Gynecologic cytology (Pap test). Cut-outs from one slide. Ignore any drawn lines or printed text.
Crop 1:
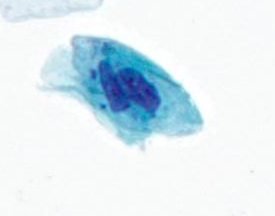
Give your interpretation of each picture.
Low-grade squamous intraepithelial lesion (LSIL). Category: epithelial cell abnormality, squamous.
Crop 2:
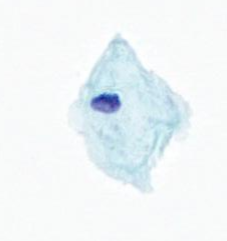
This shows intermediate squamous cell(s).
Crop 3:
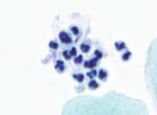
Interpretation: neutrophil(s).
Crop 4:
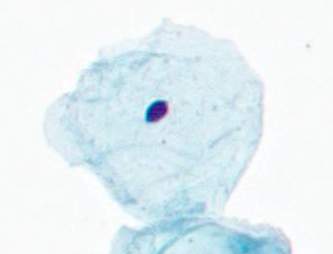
Interpretation: superficial squamous cell(s).